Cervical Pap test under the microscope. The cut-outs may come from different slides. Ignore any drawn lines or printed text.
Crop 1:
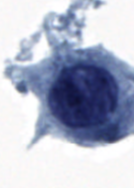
{"finding": "HSIL", "category": "epithelial cell abnormality, squamous"}
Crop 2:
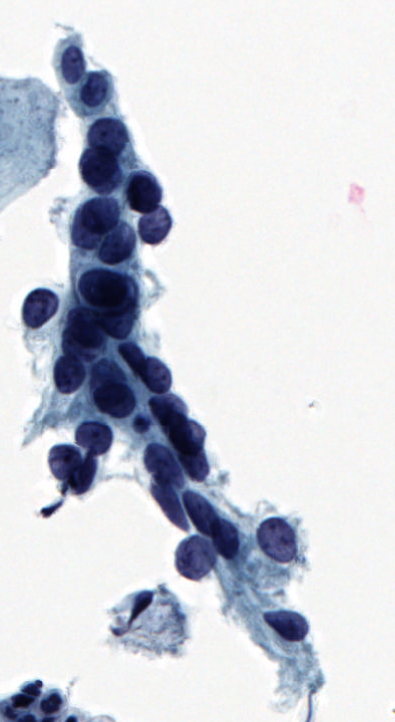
{"finding": "HSIL", "category": "epithelial cell abnormality, squamous"}
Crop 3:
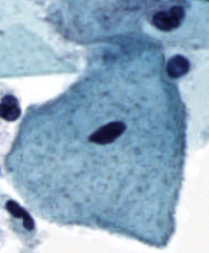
{"finding": "Gardnerella vaginalis", "category": "organism"}
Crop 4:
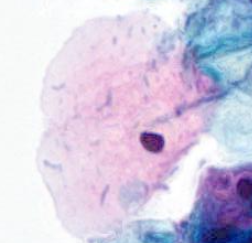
{"finding": "superficial squamous cell(s)", "category": "normal cellular component"}
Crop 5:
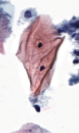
{"finding": "superficial squamous cell(s)", "category": "normal cellular component"}